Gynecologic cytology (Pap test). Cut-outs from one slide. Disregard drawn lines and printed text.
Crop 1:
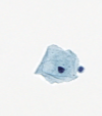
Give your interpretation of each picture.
Interpretation: intermediate squamous cell(s).
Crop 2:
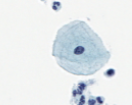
Read as intermediate squamous cell(s).
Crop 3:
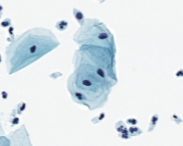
The finding here is intermediate squamous cell(s).
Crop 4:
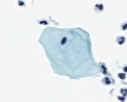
Read as superficial squamous cell(s).
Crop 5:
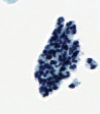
The finding here is neutrophil(s).